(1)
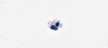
Papanicolaou-stained cervical cytology.
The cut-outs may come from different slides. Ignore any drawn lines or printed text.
This shows neutrophil(s).
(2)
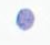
Lymphocyte(s).
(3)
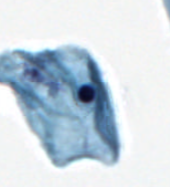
Superficial squamous cell(s). Category: normal cellular component.
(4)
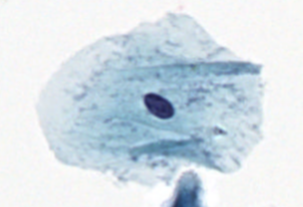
Interpretation: intermediate squamous cell(s).